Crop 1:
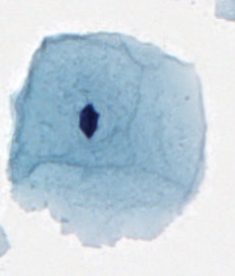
Cervical cytology, Papanicolaou stain.
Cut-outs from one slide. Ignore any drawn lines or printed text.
Seen here: superficial squamous cell(s) (category: normal cellular component).
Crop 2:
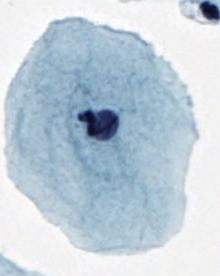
This shows intermediate squamous cell(s).
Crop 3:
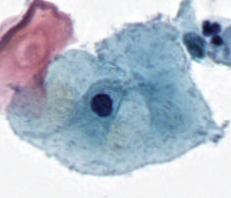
Intermediate squamous cell(s).